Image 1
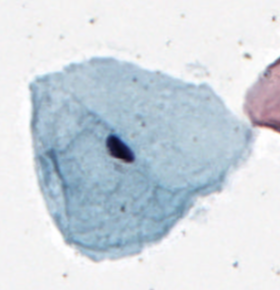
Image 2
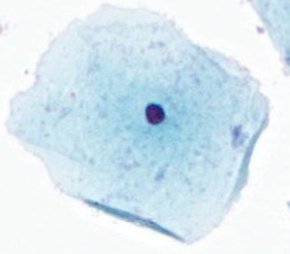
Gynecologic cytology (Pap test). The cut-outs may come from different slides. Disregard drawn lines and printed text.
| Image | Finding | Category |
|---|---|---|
| 1 | superficial squamous cell(s) | normal cellular component |
| 2 | superficial squamous cell(s) | normal cellular component |